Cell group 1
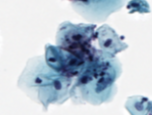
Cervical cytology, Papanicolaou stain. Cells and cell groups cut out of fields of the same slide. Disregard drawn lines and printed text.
The finding here is fungal organisms morphologically consistent with Candida spp.
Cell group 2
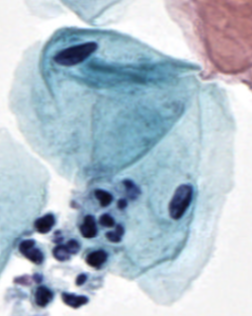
The finding here is superficial squamous cell(s).
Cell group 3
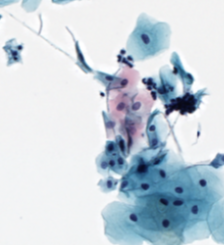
Interpretation: fungal organisms morphologically consistent with Candida spp.
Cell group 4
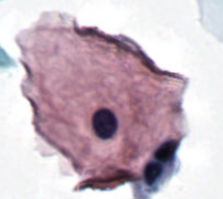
Interpretation: superficial squamous cell(s).
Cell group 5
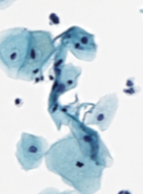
This shows fungal organisms morphologically consistent with Candida spp.
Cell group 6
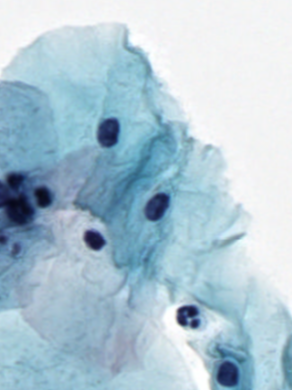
The finding here is superficial squamous cell(s).
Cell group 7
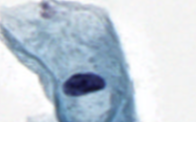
The finding here is superficial squamous cell(s).
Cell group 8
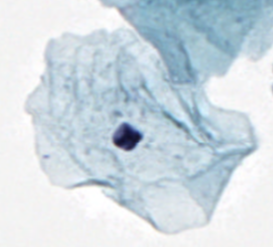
Interpretation: superficial squamous cell(s).